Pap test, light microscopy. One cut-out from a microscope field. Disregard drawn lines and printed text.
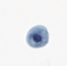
This shows squamous metaplasia.